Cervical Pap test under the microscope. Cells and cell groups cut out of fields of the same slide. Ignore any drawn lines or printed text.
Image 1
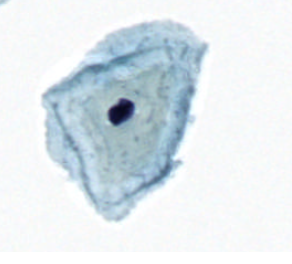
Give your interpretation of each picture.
Seen here: superficial squamous cell(s) (category: normal cellular component).
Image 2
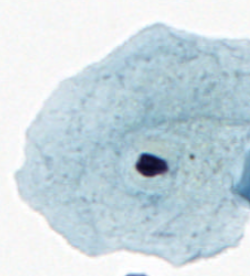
Seen here: superficial squamous cell(s) (category: normal cellular component).
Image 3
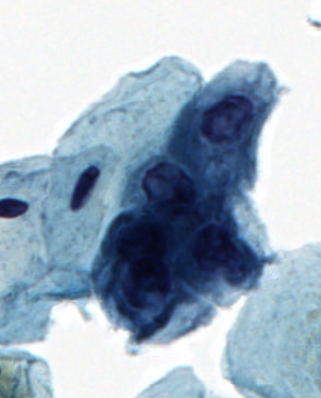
The finding here is low-grade squamous intraepithelial lesion (LSIL).
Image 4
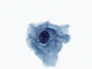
The finding here is atypical squamous cells of undetermined significance (ASC-US).
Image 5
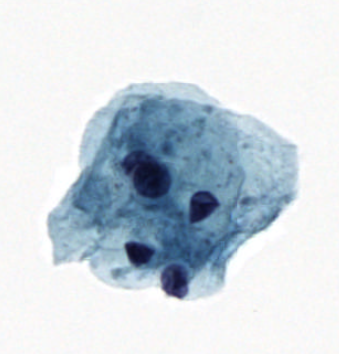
The finding here is intermediate squamous cell(s).